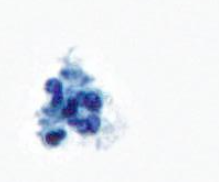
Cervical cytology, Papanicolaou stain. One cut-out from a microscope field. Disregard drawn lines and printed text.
Polymorphonuclear neutrophil(s).